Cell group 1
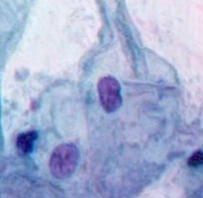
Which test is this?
Gynecologic cytology (Pap test).
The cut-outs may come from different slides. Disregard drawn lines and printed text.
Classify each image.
Interpretation: intermediate squamous cell(s).
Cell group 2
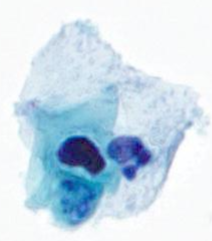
Interpretation: LSIL.
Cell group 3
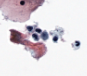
Read as Trichomonas vaginalis.